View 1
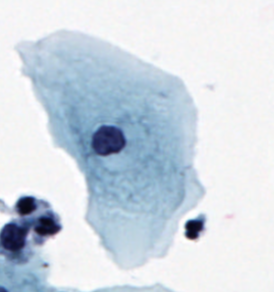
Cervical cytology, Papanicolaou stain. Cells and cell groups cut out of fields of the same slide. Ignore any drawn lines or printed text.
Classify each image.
Seen here: superficial squamous cell(s) (category: normal cellular component).
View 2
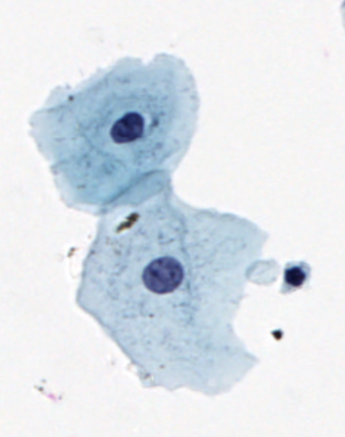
Interpretation: intermediate squamous cell(s).
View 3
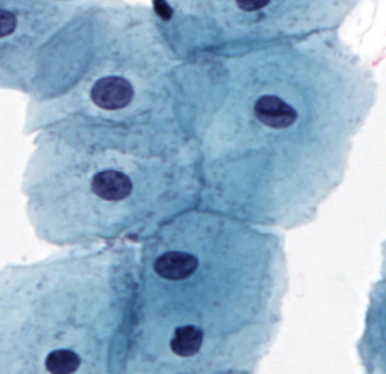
Read as intermediate squamous cell(s).